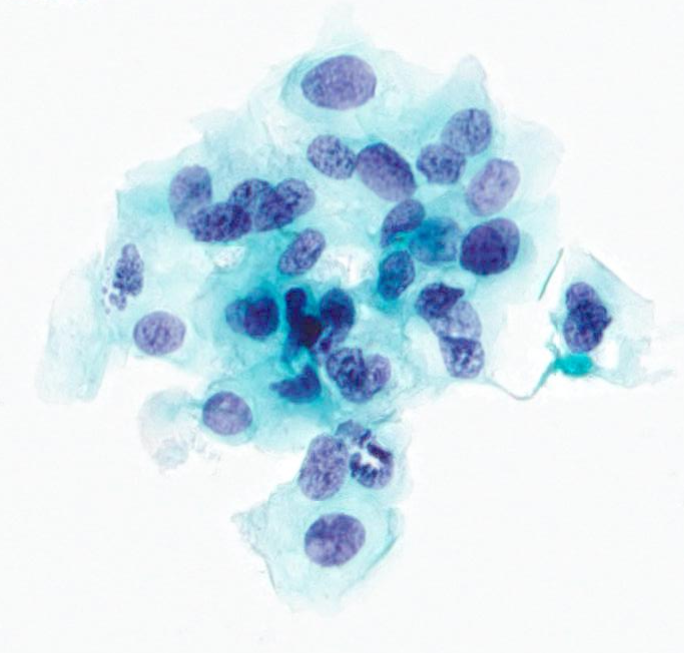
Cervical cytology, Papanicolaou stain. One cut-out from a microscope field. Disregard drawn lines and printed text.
Seen here: ASC-H (category: epithelial cell abnormality, squamous).